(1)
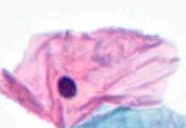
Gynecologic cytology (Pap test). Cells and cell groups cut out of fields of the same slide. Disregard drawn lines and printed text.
The finding here is superficial squamous cell(s).
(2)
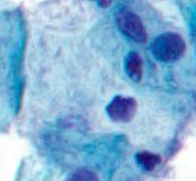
Gardnerella vaginalis (shift in flora suggestive of bacterial vaginosis).
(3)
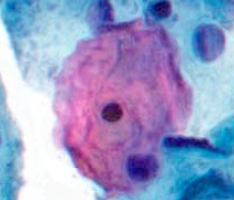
Read as superficial squamous cell(s).
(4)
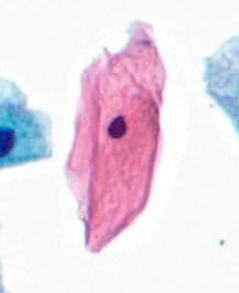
This shows superficial squamous cell(s).
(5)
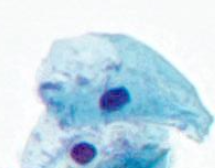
The finding here is superficial squamous cell(s).